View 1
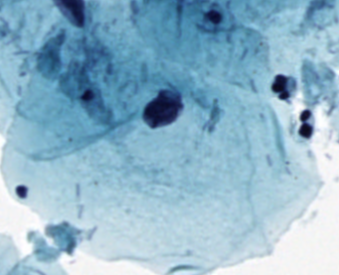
Pap test, light microscopy.
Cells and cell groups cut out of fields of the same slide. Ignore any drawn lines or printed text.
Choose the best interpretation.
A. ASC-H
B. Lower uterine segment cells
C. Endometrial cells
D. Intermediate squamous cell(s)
D. Intermediate squamous cell(s)
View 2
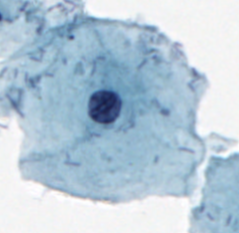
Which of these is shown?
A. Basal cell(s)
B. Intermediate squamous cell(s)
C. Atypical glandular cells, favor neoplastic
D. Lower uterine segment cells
B. Intermediate squamous cell(s)
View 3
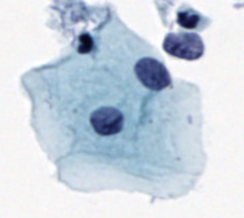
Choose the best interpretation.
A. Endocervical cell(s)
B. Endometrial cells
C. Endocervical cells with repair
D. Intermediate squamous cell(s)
D. Intermediate squamous cell(s)